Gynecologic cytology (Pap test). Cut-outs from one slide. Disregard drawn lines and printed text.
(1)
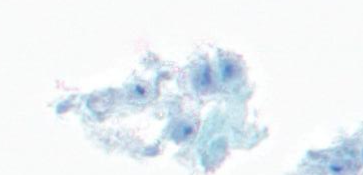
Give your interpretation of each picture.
Interpretation: Trichomonas vaginalis.
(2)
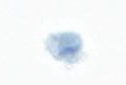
This shows Trichomonas vaginalis.
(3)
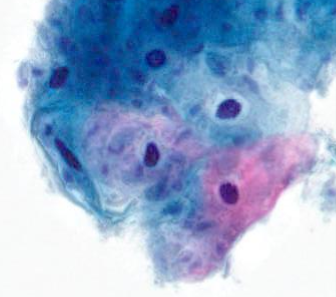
Trichomonas vaginalis.
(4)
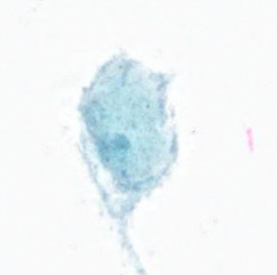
Read as superficial squamous cell(s).
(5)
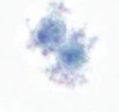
Interpretation: Trichomonas vaginalis.
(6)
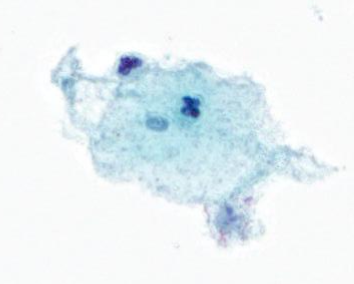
Read as Trichomonas vaginalis.
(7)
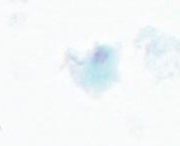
Seen here: Trichomonas vaginalis (category: organism).
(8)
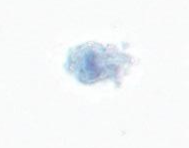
Interpretation: Trichomonas vaginalis.